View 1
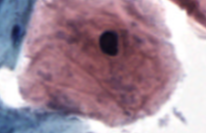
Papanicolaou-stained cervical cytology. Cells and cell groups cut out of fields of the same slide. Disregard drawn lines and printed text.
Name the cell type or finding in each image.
Interpretation: superficial squamous cell(s).
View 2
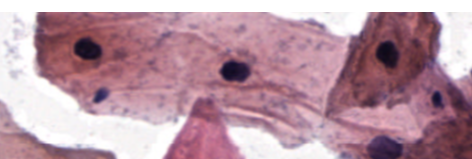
This shows superficial squamous cell(s).
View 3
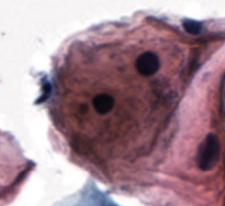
Superficial squamous cell(s). Category: normal cellular component.
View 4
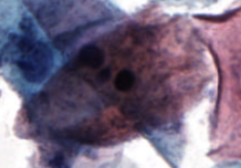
Superficial squamous cell(s).
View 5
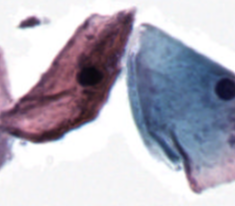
The finding here is superficial squamous cell(s).
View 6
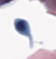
This shows squamous metaplasia.